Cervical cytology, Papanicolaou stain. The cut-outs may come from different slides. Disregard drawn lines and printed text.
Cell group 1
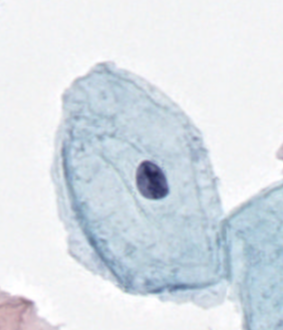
{"finding": "intermediate squamous cell(s)", "category": "normal cellular component"}
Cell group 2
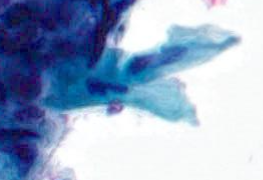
{"finding": "squamous metaplasia", "category": "non-neoplastic finding"}
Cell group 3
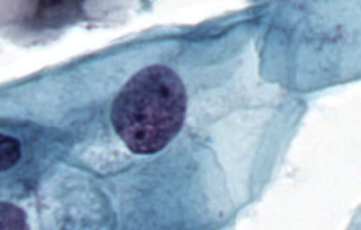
{"finding": "LSIL", "category": "epithelial cell abnormality, squamous"}
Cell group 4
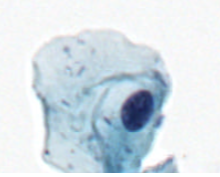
{"finding": "ASC-US", "category": "epithelial cell abnormality, squamous"}
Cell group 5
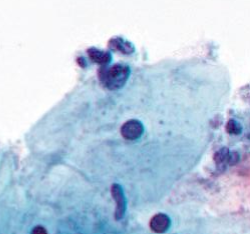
{"finding": "intermediate squamous cell(s)", "category": "normal cellular component"}